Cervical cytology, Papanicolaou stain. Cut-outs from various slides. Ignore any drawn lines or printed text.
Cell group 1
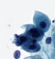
Interpretation: squamous metaplasia.
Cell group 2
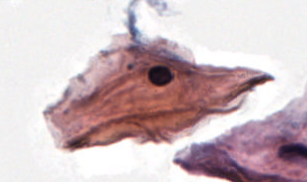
The finding here is superficial squamous cell(s).
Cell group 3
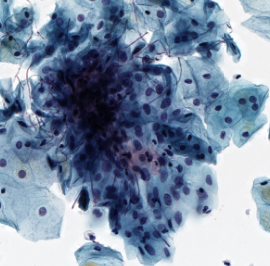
Interpretation: Candida spp.
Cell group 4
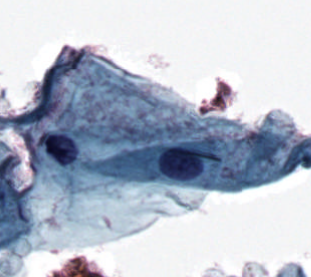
Intermediate squamous cell(s). Category: normal cellular component.
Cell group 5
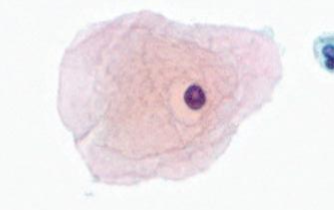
Interpretation: superficial squamous cell(s).